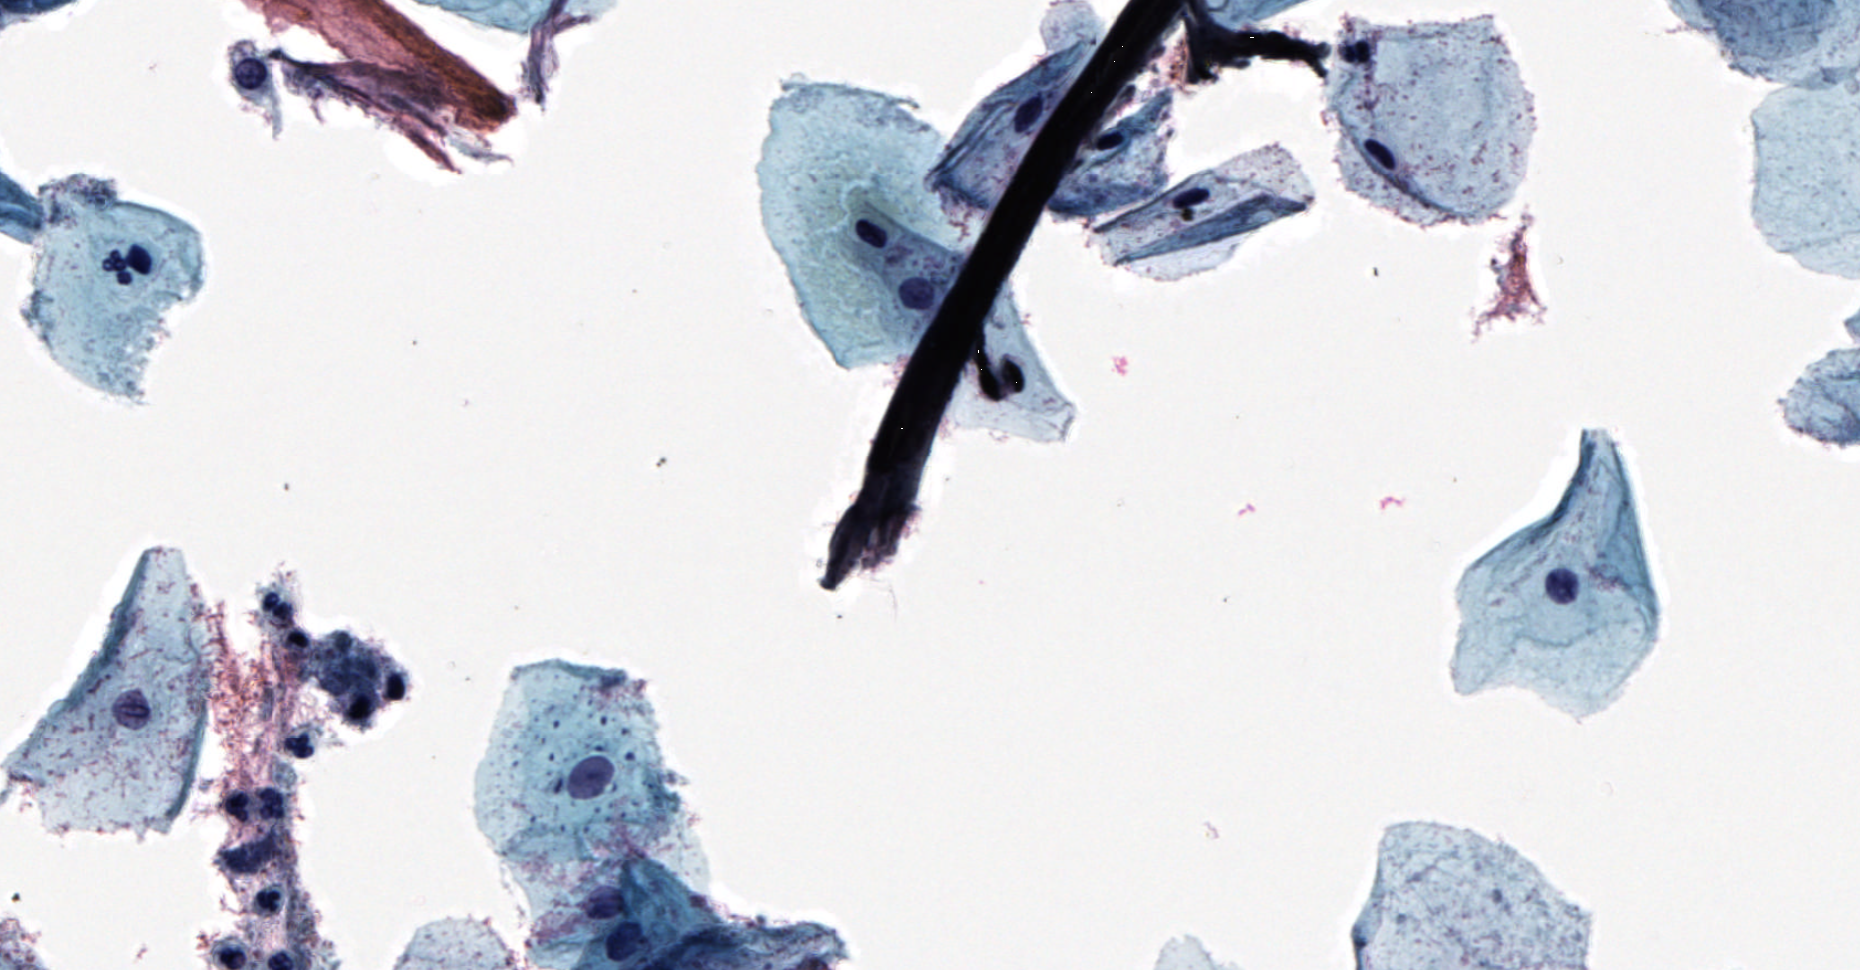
Papanicolaou-stained cervical cytology.
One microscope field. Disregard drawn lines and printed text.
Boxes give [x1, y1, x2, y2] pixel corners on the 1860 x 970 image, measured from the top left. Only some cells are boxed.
1. Intermediate squamous cell(s): [17, 530, 203, 858]
2. Intermediate squamous cell(s): [1413, 405, 1742, 776]